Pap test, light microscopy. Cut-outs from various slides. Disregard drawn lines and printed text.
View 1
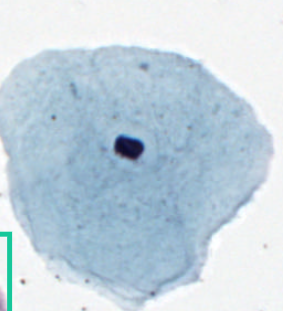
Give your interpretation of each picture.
Read as superficial squamous cell(s).
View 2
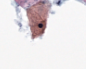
Interpretation: keratotic change.
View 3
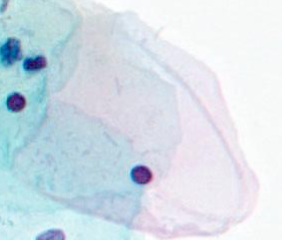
Superficial squamous cell(s). Category: normal cellular component.
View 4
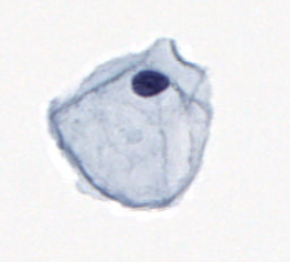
Intermediate squamous cell(s).
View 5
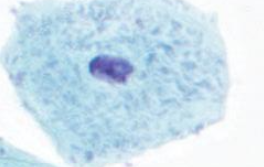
Gardnerella vaginalis. Category: organism.
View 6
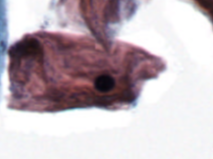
Interpretation: superficial squamous cell(s).